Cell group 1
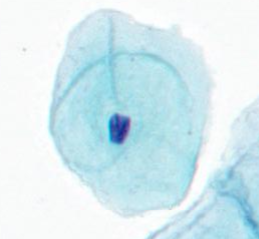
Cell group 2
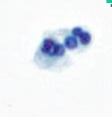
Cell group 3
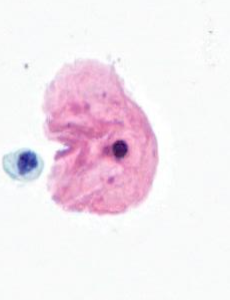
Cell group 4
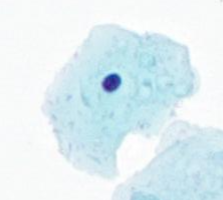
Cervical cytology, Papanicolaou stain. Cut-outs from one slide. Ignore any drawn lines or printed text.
Cell group 1: intermediate squamous cell(s)
Cell group 2: polymorphonuclear neutrophil(s)
Cell group 3: superficial squamous cell(s)
Cell group 4: superficial squamous cell(s)